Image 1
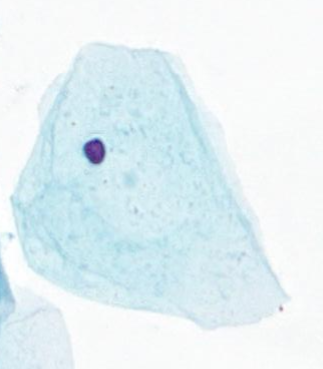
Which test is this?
Pap test, light microscopy.
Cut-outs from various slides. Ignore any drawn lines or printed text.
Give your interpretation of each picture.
Interpretation: superficial squamous cell(s).
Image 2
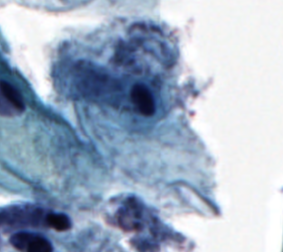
This shows Gardnerella vaginalis (shift in flora suggestive of bacterial vaginosis).
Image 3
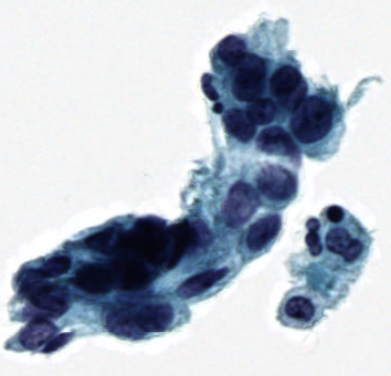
This shows endocervical glandular cell(s).
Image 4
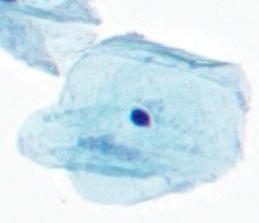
Superficial squamous cell(s). Category: normal cellular component.